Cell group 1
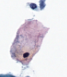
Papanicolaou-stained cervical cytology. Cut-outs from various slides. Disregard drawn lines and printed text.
Superficial squamous cell(s). Category: normal cellular component.
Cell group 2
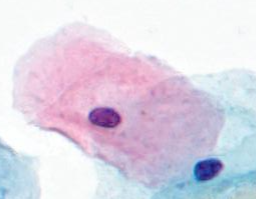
This shows superficial squamous cell(s).
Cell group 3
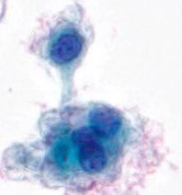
Read as HSIL.
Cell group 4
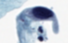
This shows ASC-H.
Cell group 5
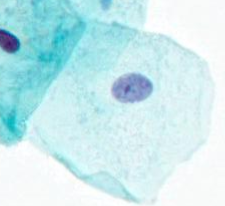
Intermediate squamous cell(s). Category: normal cellular component.
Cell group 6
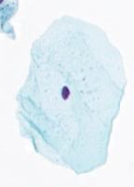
Superficial squamous cell(s).
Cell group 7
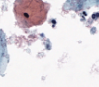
The finding here is Trichomonas vaginalis.
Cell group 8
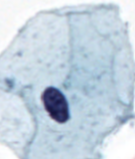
Intermediate squamous cell(s). Category: normal cellular component.